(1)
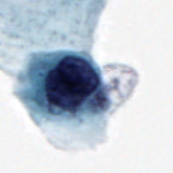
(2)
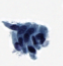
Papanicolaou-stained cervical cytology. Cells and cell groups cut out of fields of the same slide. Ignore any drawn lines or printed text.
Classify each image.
Image 1: atypical squamous cells, cannot exclude HSIL (ASC-H)
Image 2: endocervical cell(s)